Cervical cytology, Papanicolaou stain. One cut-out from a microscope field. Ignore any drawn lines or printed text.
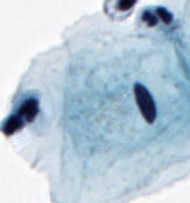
Superficial squamous cell(s).